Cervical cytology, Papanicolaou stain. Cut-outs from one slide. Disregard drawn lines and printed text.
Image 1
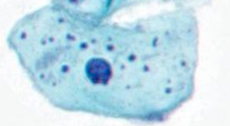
Intermediate squamous cell(s). Category: normal cellular component.
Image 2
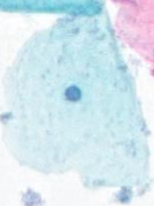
Read as superficial squamous cell(s).
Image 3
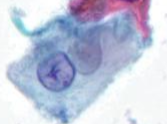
Seen here: cell(s) infected with herpes simplex virus (HSV) (category: organism).